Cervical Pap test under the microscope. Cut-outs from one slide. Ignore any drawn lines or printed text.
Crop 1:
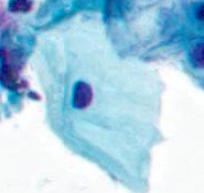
Read as superficial squamous cell(s).
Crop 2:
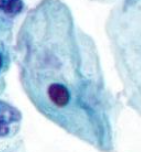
Superficial squamous cell(s).